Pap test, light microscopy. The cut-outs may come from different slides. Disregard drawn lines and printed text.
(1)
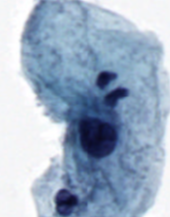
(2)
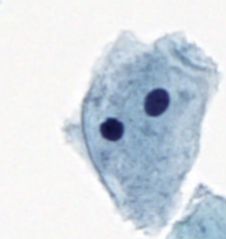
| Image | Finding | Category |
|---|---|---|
| 1 | intermediate squamous cell(s) | normal cellular component |
| 2 | intermediate squamous cell(s) | normal cellular component |